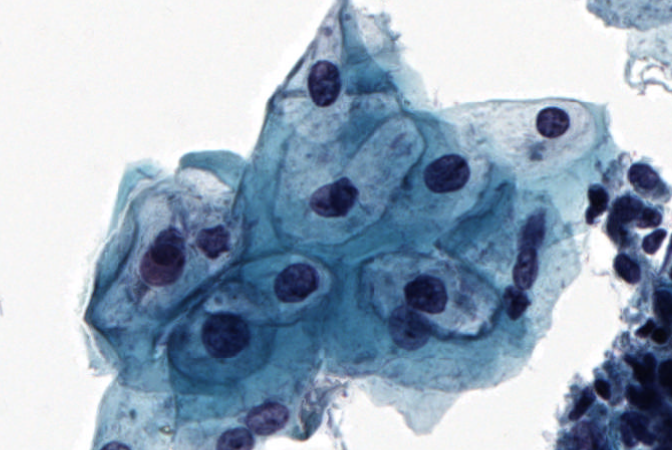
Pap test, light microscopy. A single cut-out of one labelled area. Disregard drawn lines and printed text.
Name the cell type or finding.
Read as low-grade squamous intraepithelial lesion (LSIL).